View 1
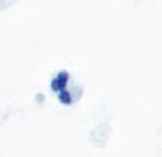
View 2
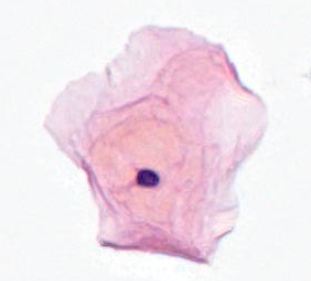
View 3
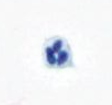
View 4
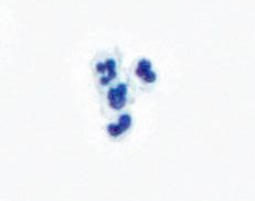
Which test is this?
Gynecologic cytology (Pap test).
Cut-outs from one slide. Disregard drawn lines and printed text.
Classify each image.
View 1: polymorphonuclear neutrophil(s)
View 2: superficial squamous cell(s)
View 3: polymorphonuclear neutrophil(s)
View 4: polymorphonuclear neutrophil(s)